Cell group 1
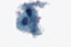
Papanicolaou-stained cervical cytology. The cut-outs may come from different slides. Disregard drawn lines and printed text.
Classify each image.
The finding here is parabasal cell(s).
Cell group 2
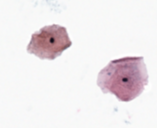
Seen here: superficial squamous cell(s) (category: normal cellular component).
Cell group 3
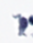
Endocervical cell(s).